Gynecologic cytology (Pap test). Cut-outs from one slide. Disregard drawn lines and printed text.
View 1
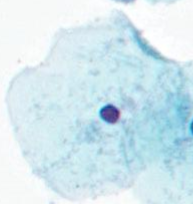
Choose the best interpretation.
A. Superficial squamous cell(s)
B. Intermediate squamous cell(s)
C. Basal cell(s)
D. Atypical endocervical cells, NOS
A. Superficial squamous cell(s)
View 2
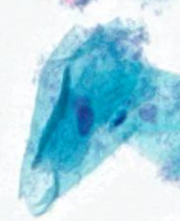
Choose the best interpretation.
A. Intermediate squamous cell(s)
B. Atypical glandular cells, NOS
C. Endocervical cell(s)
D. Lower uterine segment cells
A. Intermediate squamous cell(s)
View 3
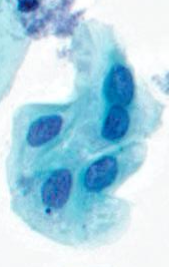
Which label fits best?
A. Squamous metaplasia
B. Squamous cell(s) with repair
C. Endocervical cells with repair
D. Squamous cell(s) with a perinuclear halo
A. Squamous metaplasia